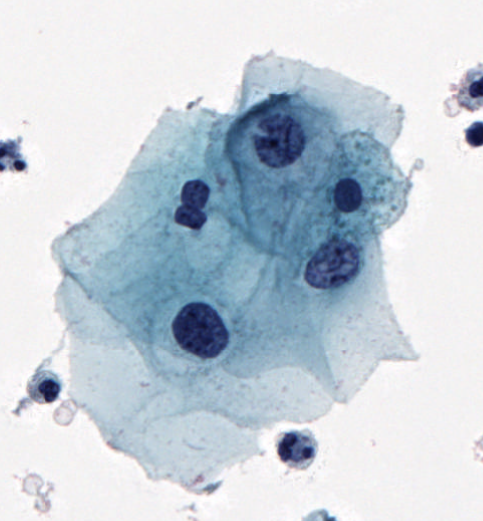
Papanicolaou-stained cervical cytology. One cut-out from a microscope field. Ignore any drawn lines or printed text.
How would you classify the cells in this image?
This shows atypical squamous cells of undetermined significance (ASC-US).